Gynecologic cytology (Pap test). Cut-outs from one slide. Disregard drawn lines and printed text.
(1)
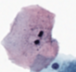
Seen here: superficial squamous cell(s) (category: normal cellular component).
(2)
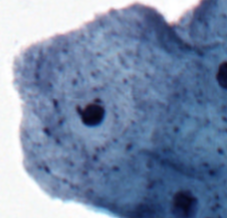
Interpretation: superficial squamous cell(s).